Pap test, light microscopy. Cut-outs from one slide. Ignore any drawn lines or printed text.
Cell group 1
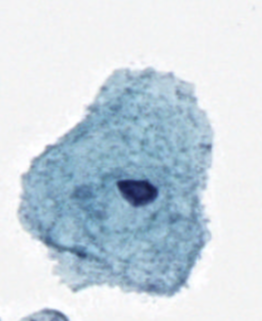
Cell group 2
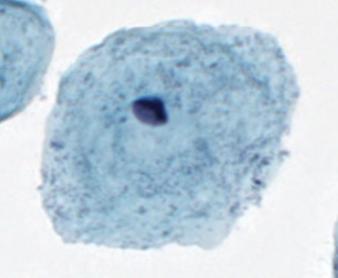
Cell group 1: intermediate squamous cell(s)
Cell group 2: intermediate squamous cell(s)